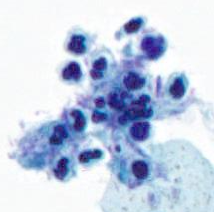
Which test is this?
Gynecologic cytology (Pap test).
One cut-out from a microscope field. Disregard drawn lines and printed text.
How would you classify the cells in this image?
This shows neutrophil(s).